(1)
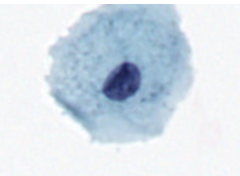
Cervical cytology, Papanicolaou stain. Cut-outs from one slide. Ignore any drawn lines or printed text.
Intermediate squamous cell(s). Category: normal cellular component.
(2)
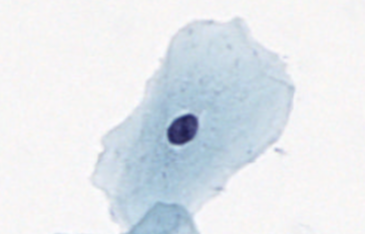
Intermediate squamous cell(s).
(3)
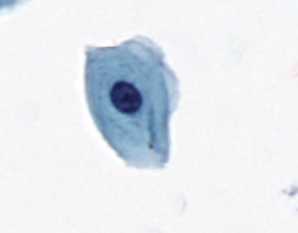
Intermediate squamous cell(s). Category: normal cellular component.
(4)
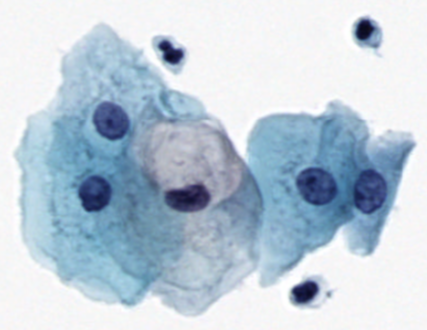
The finding here is intermediate squamous cell(s).